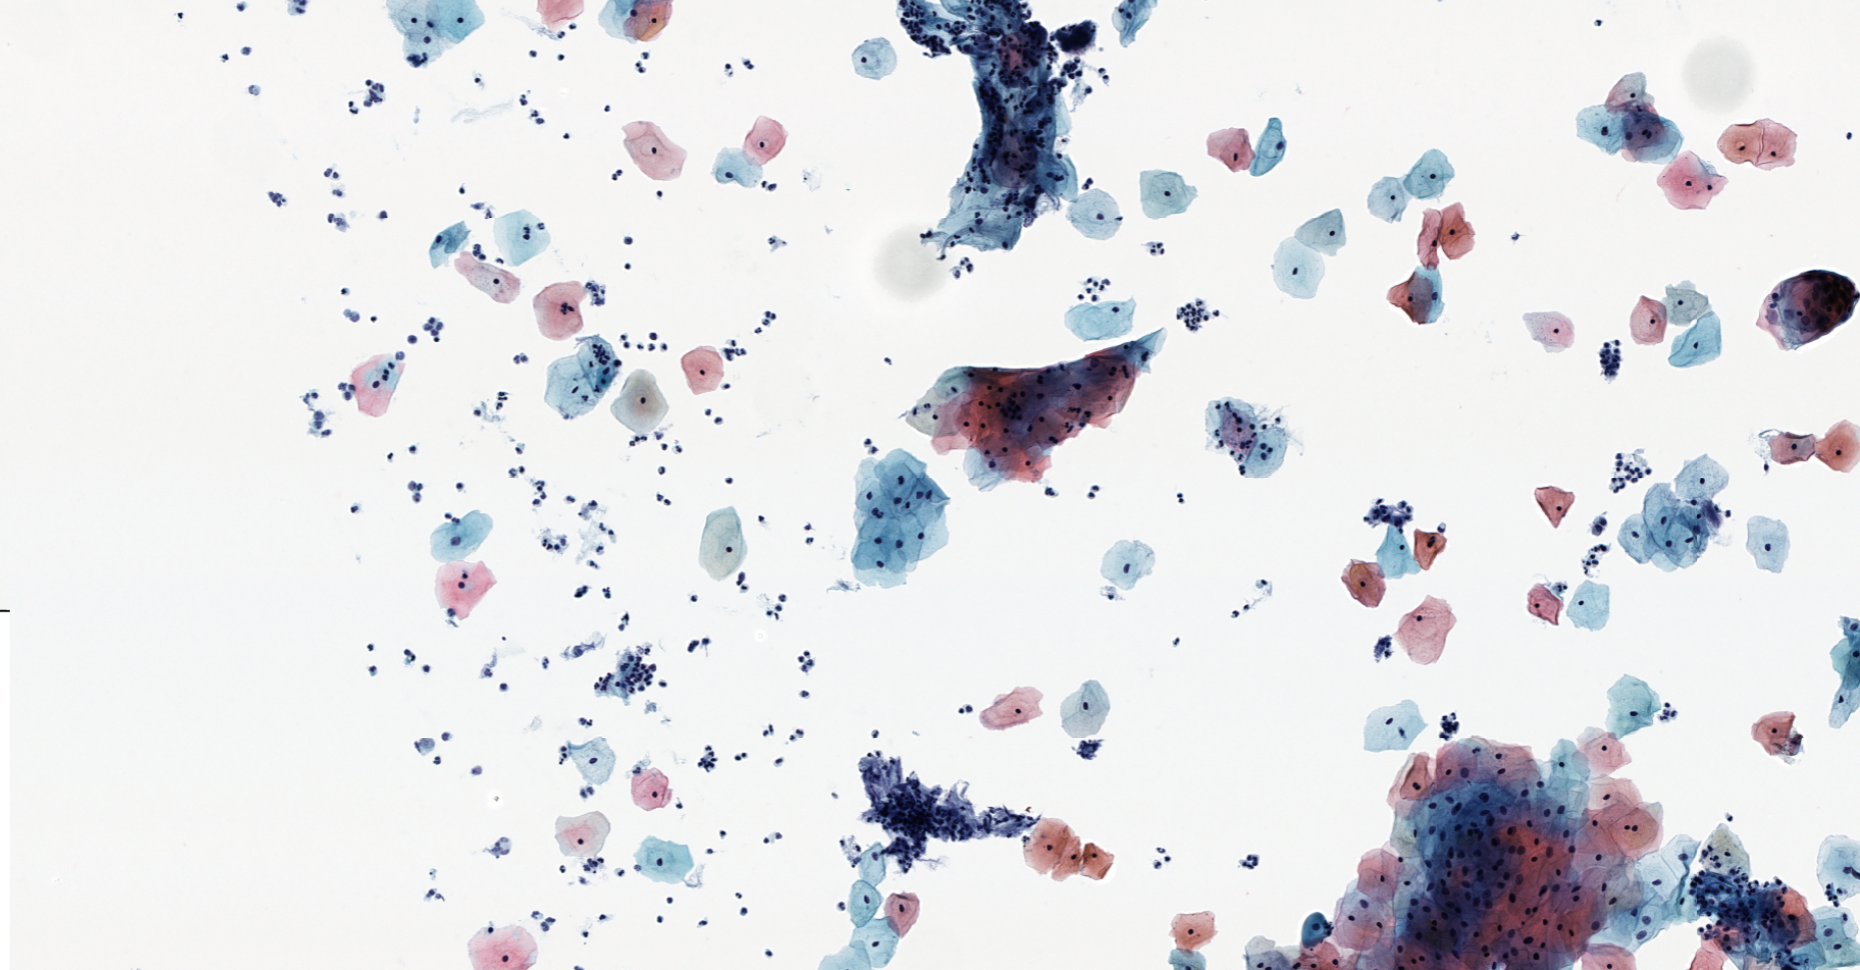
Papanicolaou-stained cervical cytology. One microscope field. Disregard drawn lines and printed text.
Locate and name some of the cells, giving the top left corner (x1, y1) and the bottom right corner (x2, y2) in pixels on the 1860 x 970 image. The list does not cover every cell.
- x1=804, y1=421, x2=1005, y2=598: intermediate squamous cell(s)